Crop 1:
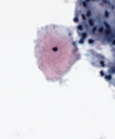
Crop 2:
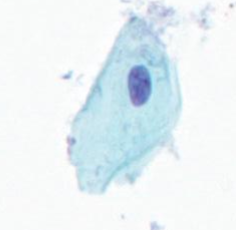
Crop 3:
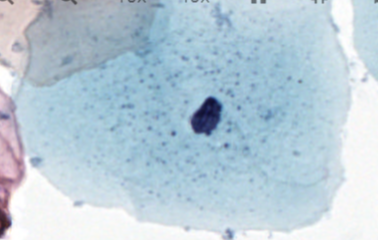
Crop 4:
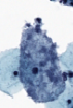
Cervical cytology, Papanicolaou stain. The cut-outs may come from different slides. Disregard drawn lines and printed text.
Crop 1: superficial squamous cell(s)
Crop 2: intermediate squamous cell(s)
Crop 3: superficial squamous cell(s)
Crop 4: Gardnerella vaginalis